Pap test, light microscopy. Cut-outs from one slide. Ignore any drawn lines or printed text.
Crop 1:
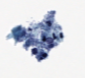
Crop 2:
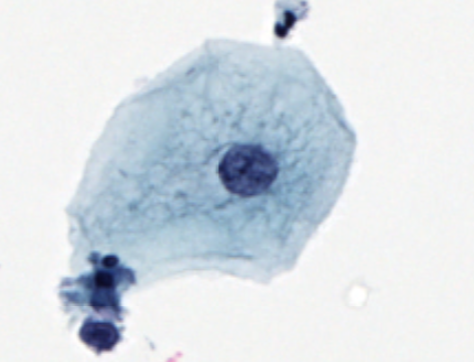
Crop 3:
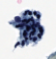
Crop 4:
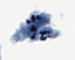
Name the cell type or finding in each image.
Crop 1: neutrophil(s)
Crop 2: intermediate squamous cell(s)
Crop 3: neutrophil(s)
Crop 4: neutrophil(s)